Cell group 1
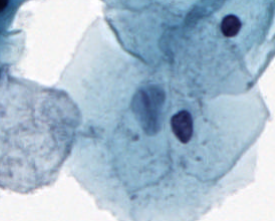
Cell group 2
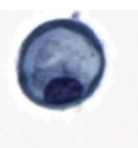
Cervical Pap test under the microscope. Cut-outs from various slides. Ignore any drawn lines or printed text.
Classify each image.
Cell group 1: Trichomonas vaginalis
Cell group 2: atypical squamous cells of undetermined significance (ASC-US)